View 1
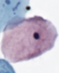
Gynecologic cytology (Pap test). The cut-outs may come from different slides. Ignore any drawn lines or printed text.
Seen here: superficial squamous cell(s) (category: normal cellular component).
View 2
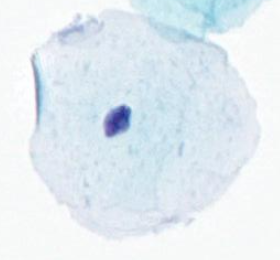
Superficial squamous cell(s).
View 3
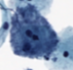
Read as Gardnerella vaginalis (shift in flora suggestive of bacterial vaginosis).